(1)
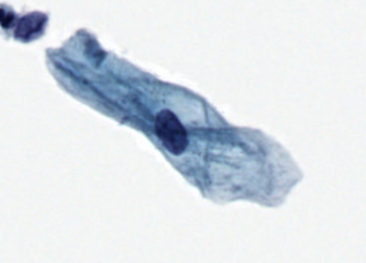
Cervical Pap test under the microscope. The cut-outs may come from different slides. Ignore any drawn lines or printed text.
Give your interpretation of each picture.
Seen here: intermediate squamous cell(s) (category: normal cellular component).
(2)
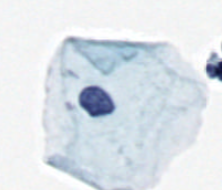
Read as intermediate squamous cell(s).
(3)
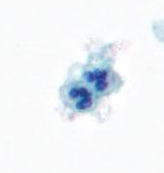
The finding here is polymorphonuclear neutrophil(s).
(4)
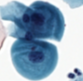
Read as squamous metaplasia.
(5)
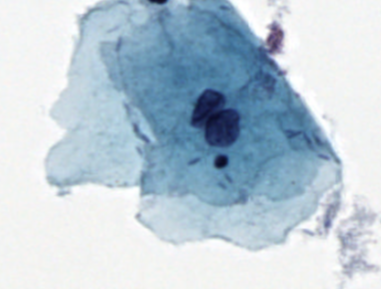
This shows intermediate squamous cell(s).
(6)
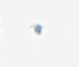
The finding here is Trichomonas vaginalis.